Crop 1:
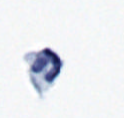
Cervical cytology, Papanicolaou stain.
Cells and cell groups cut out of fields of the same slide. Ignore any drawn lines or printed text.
Finding: neutrophil(s)
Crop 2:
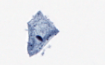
Finding: Gardnerella vaginalis (shift in flora suggestive of bacterial vaginosis)
Category: organism
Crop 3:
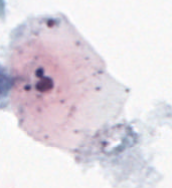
Finding: superficial squamous cell(s)
Category: normal cellular component
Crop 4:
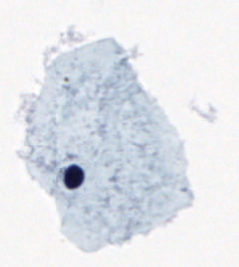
Finding: superficial squamous cell(s)
Category: normal cellular component
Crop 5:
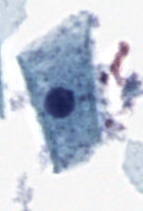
Finding: Gardnerella vaginalis (shift in flora suggestive of bacterial vaginosis)
Category: organism
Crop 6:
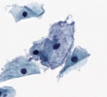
Finding: Gardnerella vaginalis (shift in flora suggestive of bacterial vaginosis)
Category: organism
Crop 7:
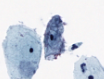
Finding: Gardnerella vaginalis (shift in flora suggestive of bacterial vaginosis)
Category: organism
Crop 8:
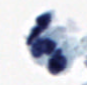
Finding: neutrophil(s)